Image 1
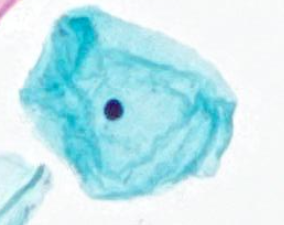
Gynecologic cytology (Pap test).
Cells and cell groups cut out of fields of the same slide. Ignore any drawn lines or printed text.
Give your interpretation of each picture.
This shows superficial squamous cell(s).
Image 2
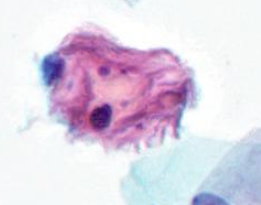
Seen here: superficial squamous cell(s) (category: normal cellular component).
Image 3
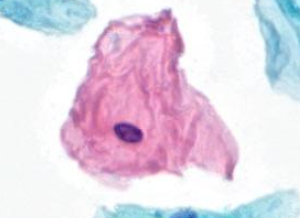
Superficial squamous cell(s).
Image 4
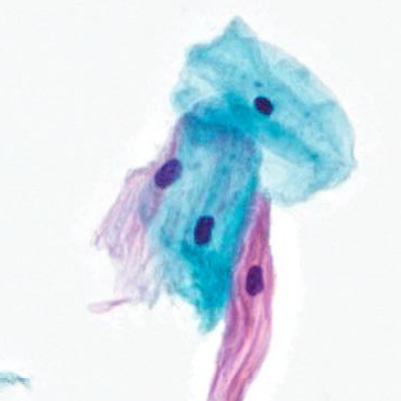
Read as superficial squamous cell(s).
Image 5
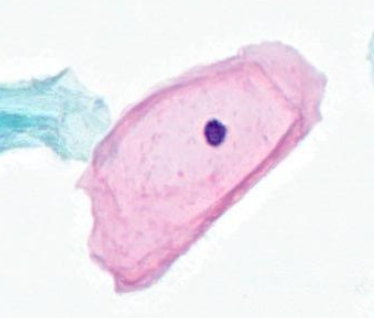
Seen here: superficial squamous cell(s) (category: normal cellular component).
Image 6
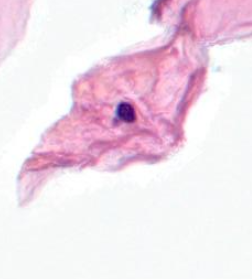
This shows superficial squamous cell(s).
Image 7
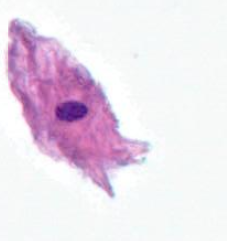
Read as atypical squamous cells of undetermined significance (ASC-US).
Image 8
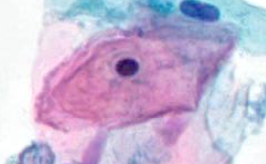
Read as superficial squamous cell(s).